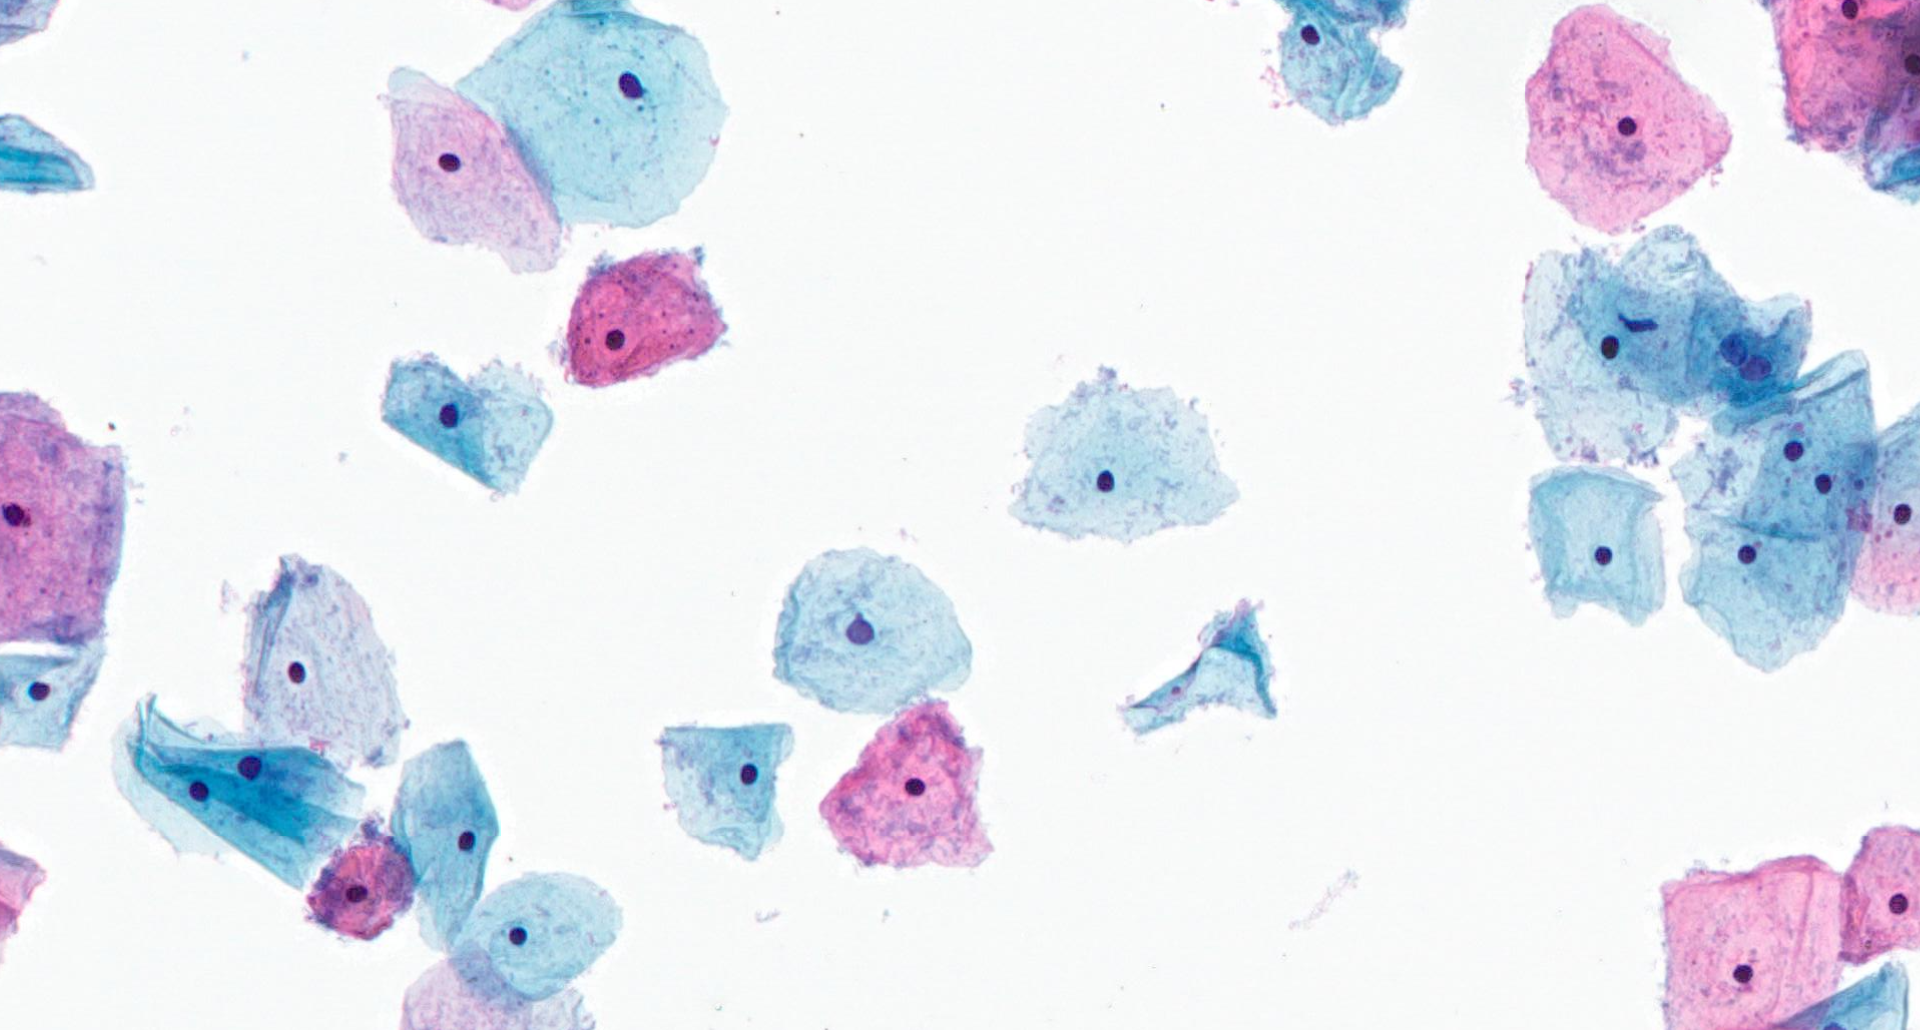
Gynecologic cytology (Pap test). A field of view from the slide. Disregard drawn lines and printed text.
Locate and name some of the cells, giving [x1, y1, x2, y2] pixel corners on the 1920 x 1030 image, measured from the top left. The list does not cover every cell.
1. Gardnerella vaginalis (shift in flora suggestive of bacterial vaginosis): [292, 806, 443, 953]
2. Gardnerella vaginalis (shift in flora suggestive of bacterial vaginosis): [529, 240, 769, 429]
3. Superficial squamous cell(s): [628, 707, 807, 900]
4. Gardnerella vaginalis (shift in flora suggestive of bacterial vaginosis): [810, 681, 1017, 902]
5. Gardnerella vaginalis (shift in flora suggestive of bacterial vaginosis): [979, 345, 1266, 577]
6. Superficial squamous cell(s): [1485, 1, 1777, 251]